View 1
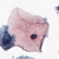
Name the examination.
Cervical cytology, Papanicolaou stain.
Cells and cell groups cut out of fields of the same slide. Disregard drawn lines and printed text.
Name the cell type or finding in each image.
Superficial squamous cell(s).
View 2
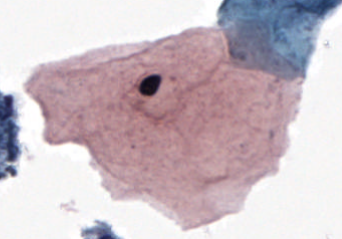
Superficial squamous cell(s).
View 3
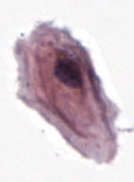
Seen here: superficial squamous cell(s) (category: normal cellular component).
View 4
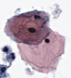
The finding here is superficial squamous cell(s).
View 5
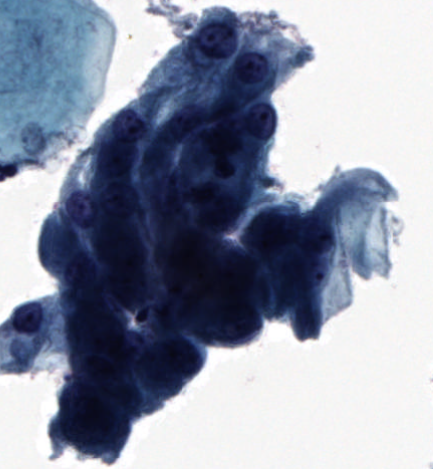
Atypical squamous cells, cannot exclude HSIL (ASC-H). Category: epithelial cell abnormality, squamous.